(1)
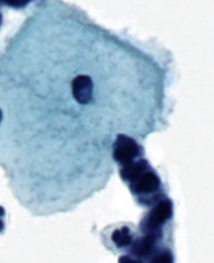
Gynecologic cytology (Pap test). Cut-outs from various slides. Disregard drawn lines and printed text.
This shows superficial squamous cell(s).
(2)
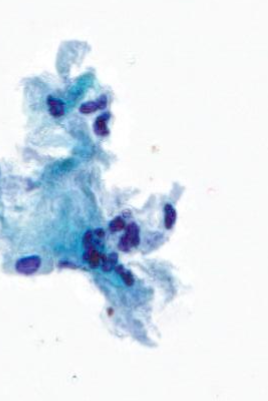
Interpretation: polymorphonuclear neutrophil(s).
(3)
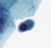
The finding here is squamous metaplasia.
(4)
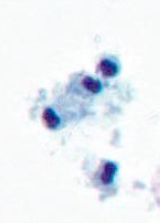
Read as polymorphonuclear neutrophil(s).
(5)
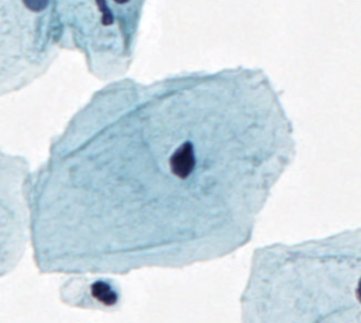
The finding here is superficial squamous cell(s).